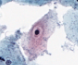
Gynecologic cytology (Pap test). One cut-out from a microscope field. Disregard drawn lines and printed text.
Interpretation: squamous cell(s) with a perinuclear halo.